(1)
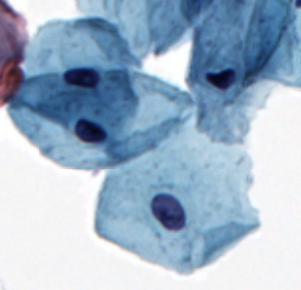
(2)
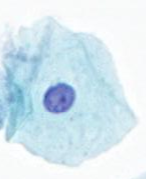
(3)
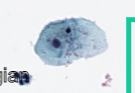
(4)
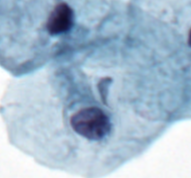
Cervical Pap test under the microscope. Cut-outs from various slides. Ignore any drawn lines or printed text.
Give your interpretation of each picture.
Image 1: intermediate squamous cell(s)
Image 2: intermediate squamous cell(s)
Image 3: intermediate squamous cell(s)
Image 4: intermediate squamous cell(s)